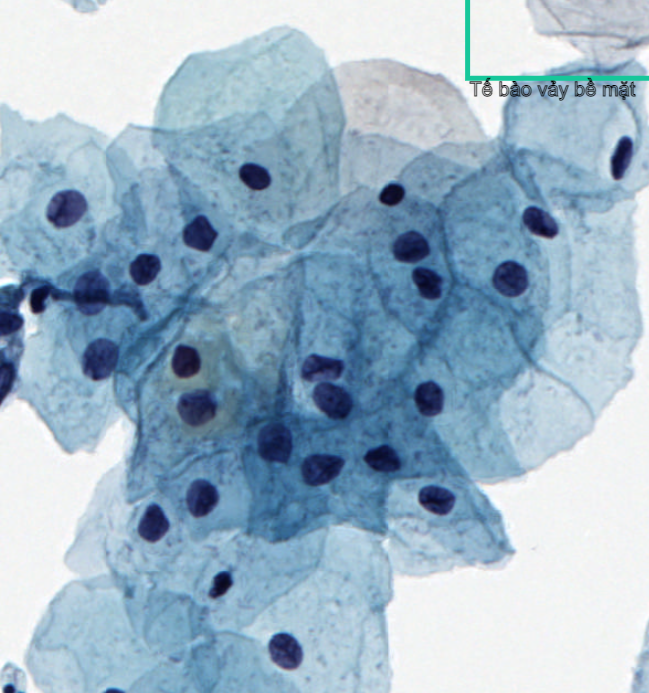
Papanicolaou-stained cervical cytology.
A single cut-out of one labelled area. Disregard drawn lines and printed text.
Finding: intermediate squamous cell(s)
Category: normal cellular component